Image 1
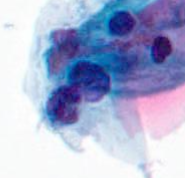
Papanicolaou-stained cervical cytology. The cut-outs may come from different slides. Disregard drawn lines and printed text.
Interpretation: LSIL.
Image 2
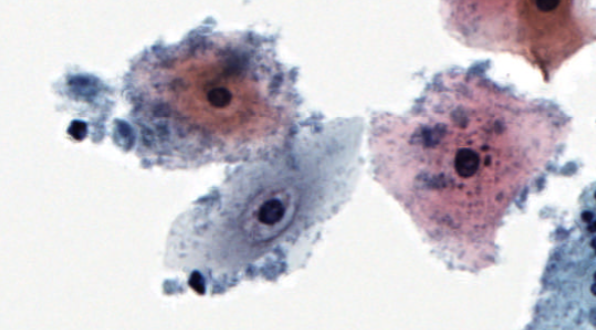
Gardnerella vaginalis (shift in flora suggestive of bacterial vaginosis). Category: organism.
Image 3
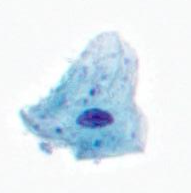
Seen here: intermediate squamous cell(s) (category: normal cellular component).